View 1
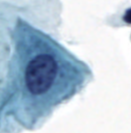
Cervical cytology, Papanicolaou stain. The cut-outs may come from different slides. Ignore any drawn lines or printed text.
Seen here: squamous metaplasia (category: non-neoplastic finding).
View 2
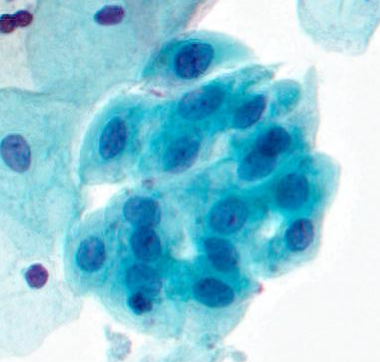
This shows squamous metaplasia.
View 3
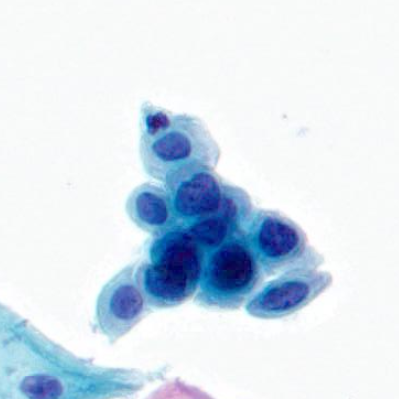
This shows atypical squamous cells, cannot exclude HSIL (ASC-H).
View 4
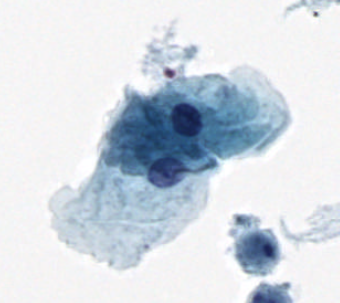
This shows Gardnerella vaginalis.
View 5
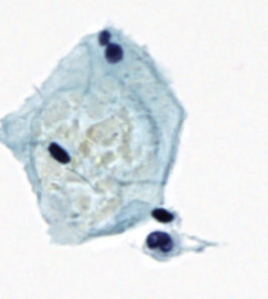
Superficial squamous cell(s). Category: normal cellular component.
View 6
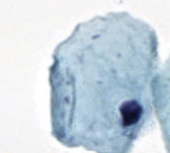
Superficial squamous cell(s).
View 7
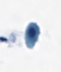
Squamous metaplasia. Category: non-neoplastic finding.
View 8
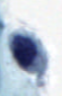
This shows basal cell(s).